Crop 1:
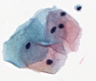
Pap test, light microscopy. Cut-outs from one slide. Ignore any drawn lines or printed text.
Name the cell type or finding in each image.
Superficial squamous cell(s). Category: normal cellular component.
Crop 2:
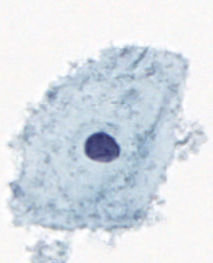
Seen here: intermediate squamous cell(s) (category: normal cellular component).
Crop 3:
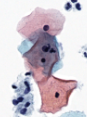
This shows superficial squamous cell(s).
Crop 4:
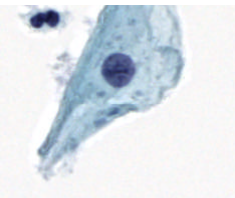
The finding here is intermediate squamous cell(s).
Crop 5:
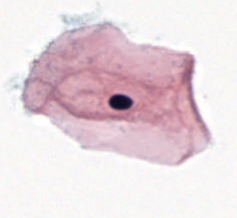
Interpretation: superficial squamous cell(s).
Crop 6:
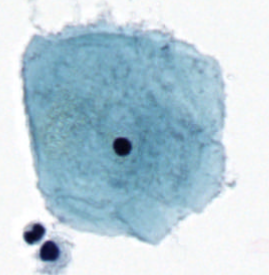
Seen here: superficial squamous cell(s) (category: normal cellular component).
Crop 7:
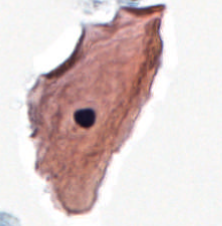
Interpretation: superficial squamous cell(s).
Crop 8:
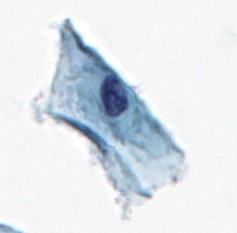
Intermediate squamous cell(s). Category: normal cellular component.